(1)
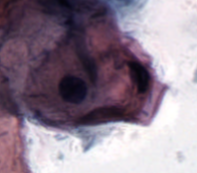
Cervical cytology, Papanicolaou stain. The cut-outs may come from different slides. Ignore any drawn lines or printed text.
The finding here is superficial squamous cell(s).
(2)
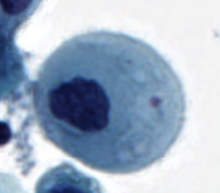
Interpretation: parabasal cell(s).
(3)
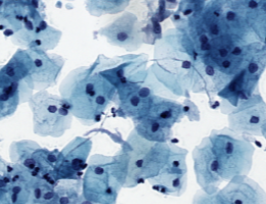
The finding here is fungal organisms morphologically consistent with Candida spp.
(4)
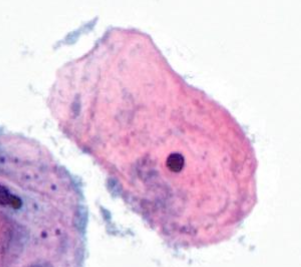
The finding here is superficial squamous cell(s).
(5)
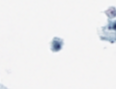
Interpretation: Trichomonas vaginalis.
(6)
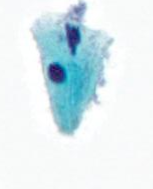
Seen here: superficial squamous cell(s) (category: normal cellular component).
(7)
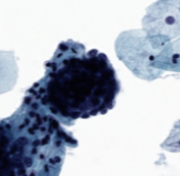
The finding here is endometrial cells.
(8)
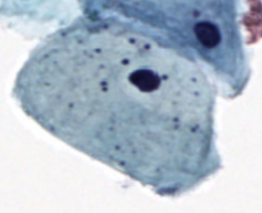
Superficial squamous cell(s). Category: normal cellular component.